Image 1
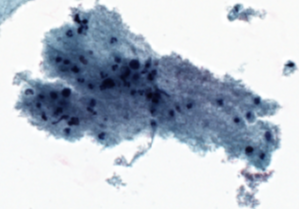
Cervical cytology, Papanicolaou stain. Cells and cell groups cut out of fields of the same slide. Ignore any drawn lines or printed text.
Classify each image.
This shows polymorphonuclear neutrophil(s).
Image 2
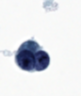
Interpretation: atypical endocervical cells, not otherwise specified.
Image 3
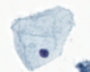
Read as superficial squamous cell(s).
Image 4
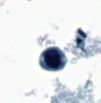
Squamous metaplasia. Category: non-neoplastic finding.
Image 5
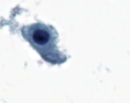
The finding here is endocervical cell(s).